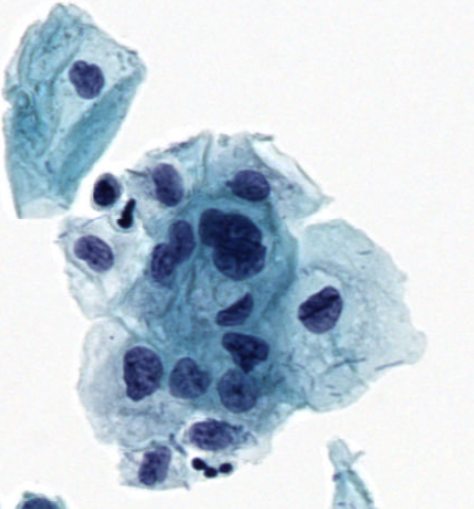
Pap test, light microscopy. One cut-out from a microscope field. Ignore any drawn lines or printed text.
LSIL.